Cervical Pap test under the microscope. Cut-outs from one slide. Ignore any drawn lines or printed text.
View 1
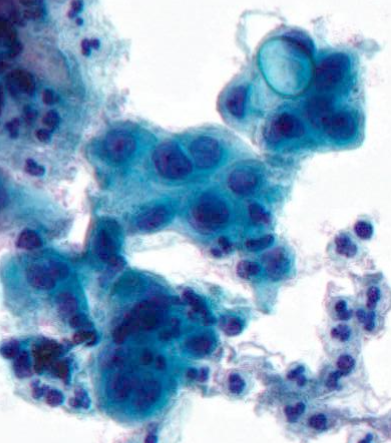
Atypical squamous cells, cannot exclude HSIL (ASC-H). Category: epithelial cell abnormality, squamous.
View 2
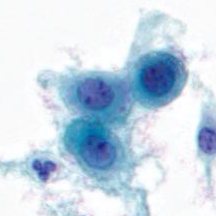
Squamous metaplasia.
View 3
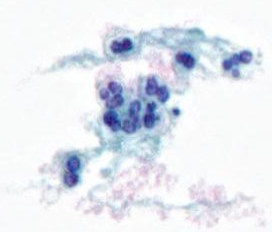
Interpretation: neutrophil(s).
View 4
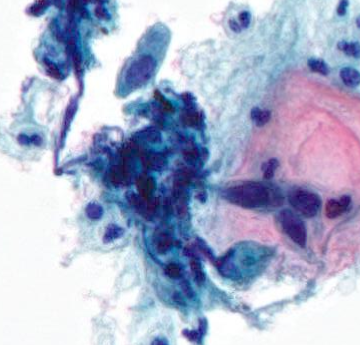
Read as atypical squamous cells, cannot exclude HSIL (ASC-H).
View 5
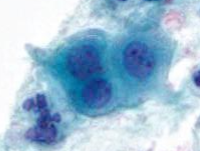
The finding here is squamous metaplasia.